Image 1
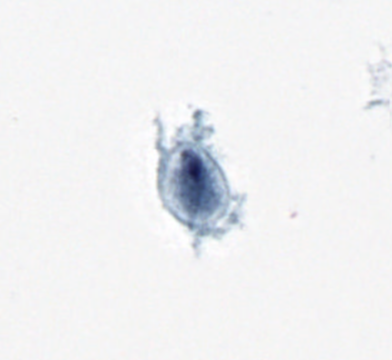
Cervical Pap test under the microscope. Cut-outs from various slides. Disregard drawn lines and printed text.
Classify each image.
Read as Trichomonas vaginalis.
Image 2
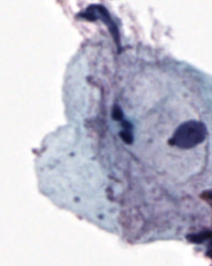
Seen here: superficial squamous cell(s) (category: normal cellular component).
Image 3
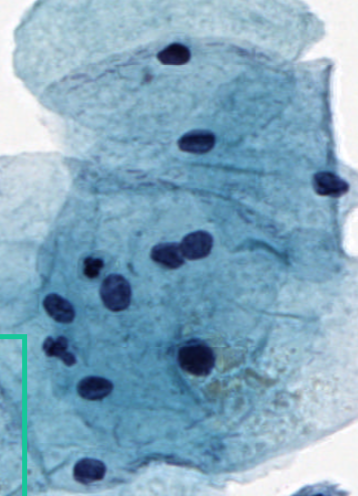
The finding here is intermediate squamous cell(s).